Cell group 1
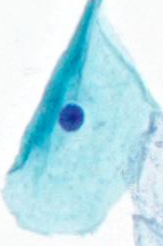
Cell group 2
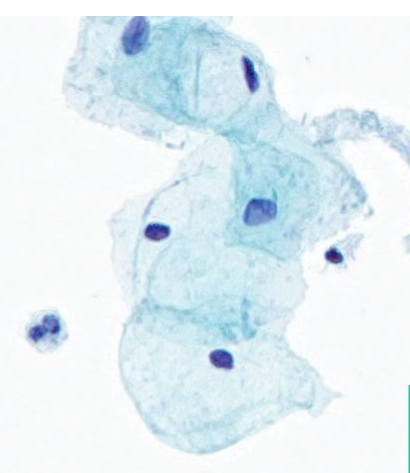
Cervical cytology, Papanicolaou stain.
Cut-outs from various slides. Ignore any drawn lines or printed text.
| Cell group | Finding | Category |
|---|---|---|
| 1 | intermediate squamous cell(s) | normal cellular component |
| 2 | superficial squamous cell(s) | normal cellular component |